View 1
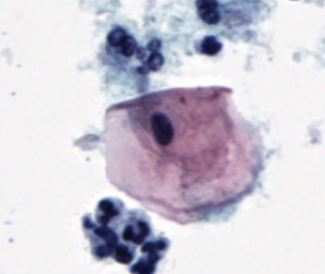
Papanicolaou-stained cervical cytology.
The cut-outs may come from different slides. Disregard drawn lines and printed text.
Finding: intermediate squamous cell(s)
Category: normal cellular component
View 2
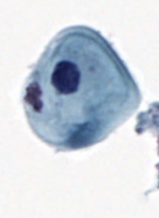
Finding: intermediate squamous cell(s)
Category: normal cellular component